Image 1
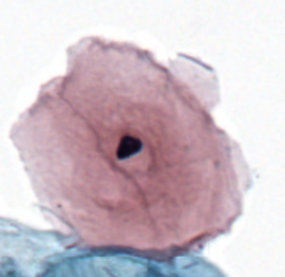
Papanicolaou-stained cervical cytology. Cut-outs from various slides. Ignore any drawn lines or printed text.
Superficial squamous cell(s). Category: normal cellular component.
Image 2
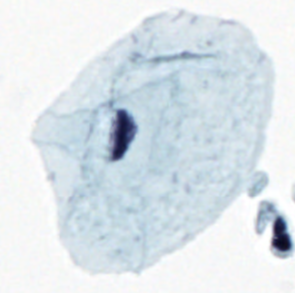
This shows superficial squamous cell(s).
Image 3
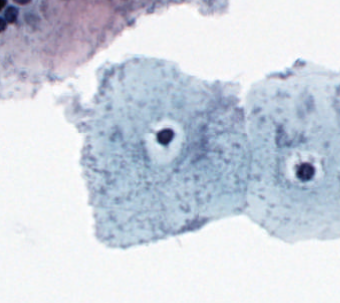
This shows squamous cell(s) with a perinuclear halo.
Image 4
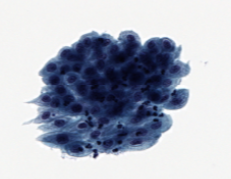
Seen here: squamous metaplasia (category: non-neoplastic finding).
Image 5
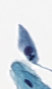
Seen here: squamous metaplasia (category: non-neoplastic finding).
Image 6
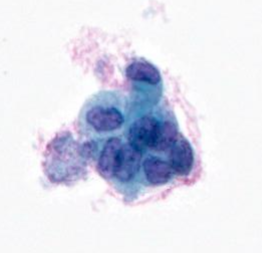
The finding here is high-grade squamous intraepithelial lesion (HSIL).